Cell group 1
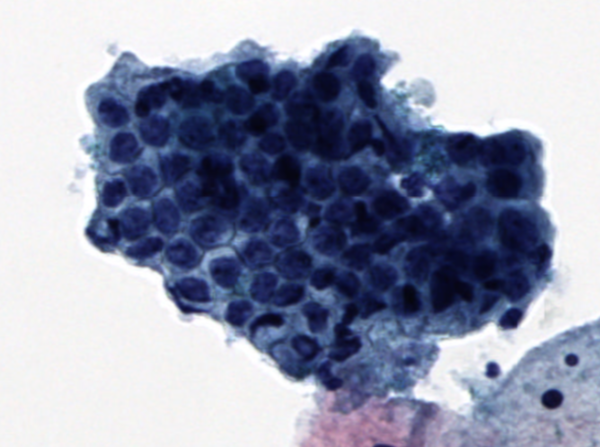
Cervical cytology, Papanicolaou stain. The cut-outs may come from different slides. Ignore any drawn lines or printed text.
The finding here is endocervical cell(s).
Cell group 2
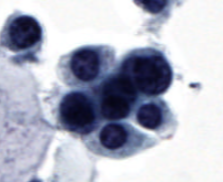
High-grade squamous intraepithelial lesion (HSIL). Category: epithelial cell abnormality, squamous.